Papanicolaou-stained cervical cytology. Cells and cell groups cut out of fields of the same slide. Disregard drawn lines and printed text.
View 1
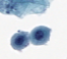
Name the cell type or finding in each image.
Read as parabasal cell(s).
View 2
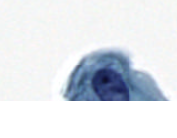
Seen here: squamous metaplasia (category: non-neoplastic finding).
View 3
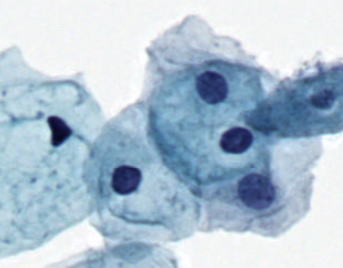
Read as intermediate squamous cell(s).
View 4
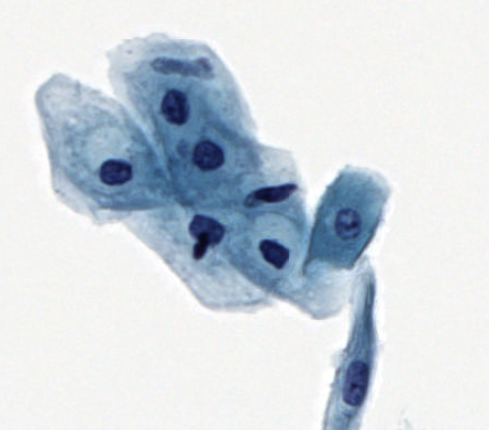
Intermediate squamous cell(s).
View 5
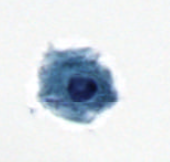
Shift in flora suggestive of bacterial vaginosis.
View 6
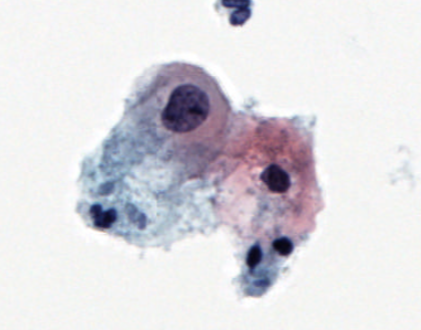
Seen here: squamous cell(s) with repair (category: non-neoplastic finding).